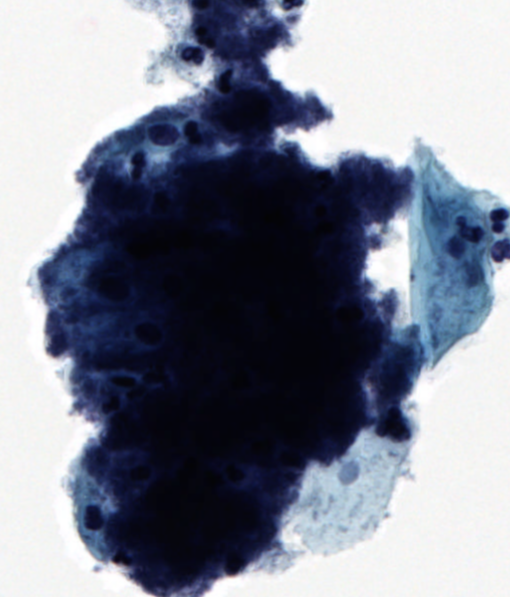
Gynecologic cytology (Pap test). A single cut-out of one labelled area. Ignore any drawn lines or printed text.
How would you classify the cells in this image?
Shift in flora suggestive of bacterial vaginosis.